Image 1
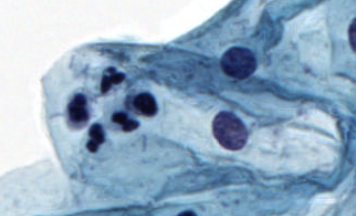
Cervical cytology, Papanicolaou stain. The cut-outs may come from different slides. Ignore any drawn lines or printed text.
{"finding": "intermediate squamous cell(s)", "category": "normal cellular component"}
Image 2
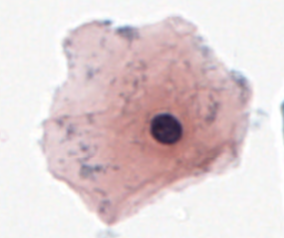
{"finding": "superficial squamous cell(s)", "category": "normal cellular component"}
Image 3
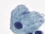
{"finding": "intermediate squamous cell(s)", "category": "normal cellular component"}